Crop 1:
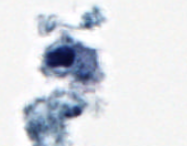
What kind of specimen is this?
Gynecologic cytology (Pap test).
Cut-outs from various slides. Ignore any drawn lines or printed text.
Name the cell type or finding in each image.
The finding here is squamous cell(s) with repair.
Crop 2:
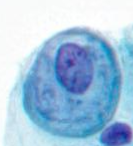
ASC-US.
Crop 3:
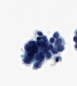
The finding here is HSIL.
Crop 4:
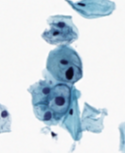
The finding here is low-grade squamous intraepithelial lesion (LSIL).
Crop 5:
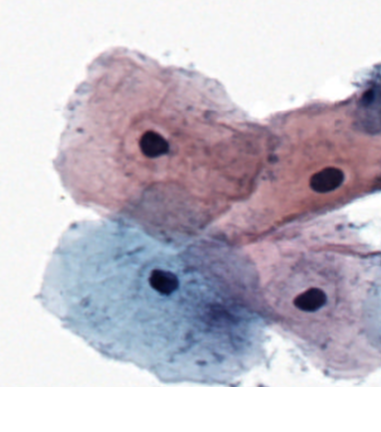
The finding here is Gardnerella vaginalis (shift in flora suggestive of bacterial vaginosis).
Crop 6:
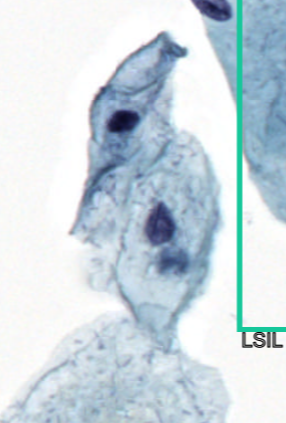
Interpretation: intermediate squamous cell(s).